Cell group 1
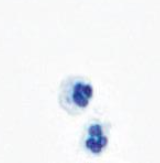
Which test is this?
Gynecologic cytology (Pap test).
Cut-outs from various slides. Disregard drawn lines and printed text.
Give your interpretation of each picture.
Neutrophil(s).
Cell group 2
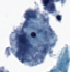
Seen here: Gardnerella vaginalis (category: organism).
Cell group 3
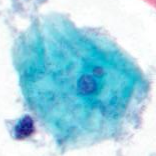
This shows Gardnerella vaginalis.